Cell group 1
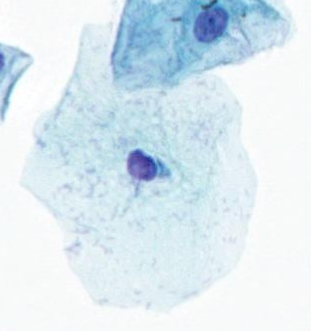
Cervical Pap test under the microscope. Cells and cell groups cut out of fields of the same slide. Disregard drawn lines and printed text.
Seen here: ASC-US (category: epithelial cell abnormality, squamous).
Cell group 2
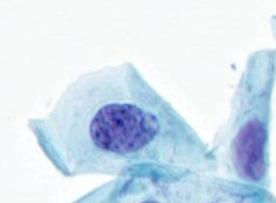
Seen here: low-grade squamous intraepithelial lesion (LSIL) (category: epithelial cell abnormality, squamous).
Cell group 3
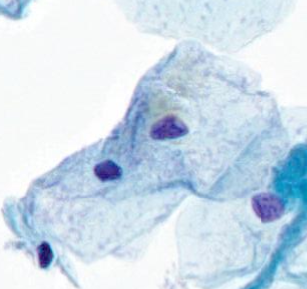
ASC-US. Category: epithelial cell abnormality, squamous.
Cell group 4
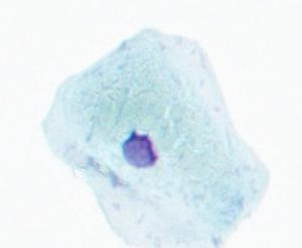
This shows ASC-US.
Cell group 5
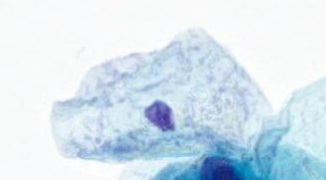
Read as ASC-US.
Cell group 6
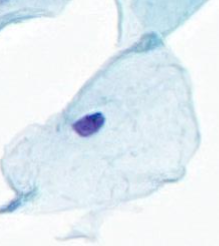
Read as ASC-US.
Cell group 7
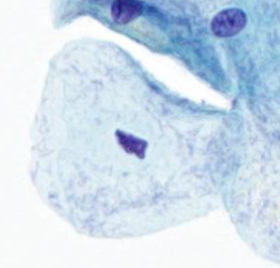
The finding here is ASC-US.
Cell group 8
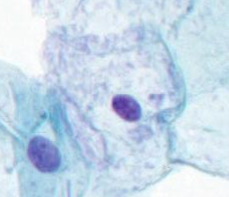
Seen here: low-grade squamous intraepithelial lesion (LSIL) (category: epithelial cell abnormality, squamous).